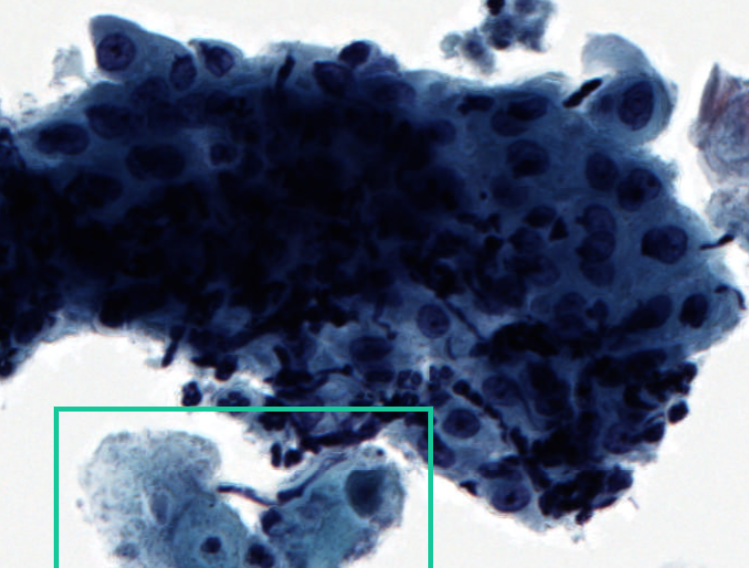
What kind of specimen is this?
Cervical cytology, Papanicolaou stain.
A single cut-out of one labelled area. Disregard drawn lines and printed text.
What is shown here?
Squamous metaplasia. Category: non-neoplastic finding.